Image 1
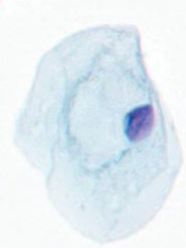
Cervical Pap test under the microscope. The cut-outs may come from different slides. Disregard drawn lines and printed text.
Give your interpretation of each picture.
Interpretation: intermediate squamous cell(s).
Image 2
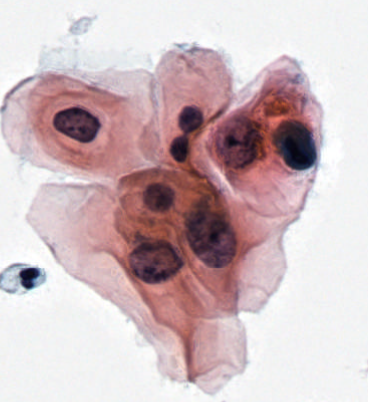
Interpretation: low-grade squamous intraepithelial lesion (LSIL).
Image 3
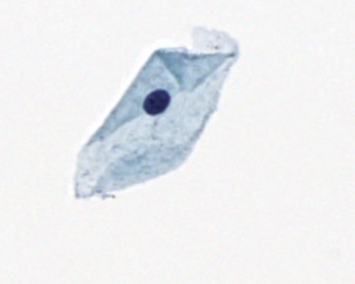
Superficial squamous cell(s). Category: normal cellular component.
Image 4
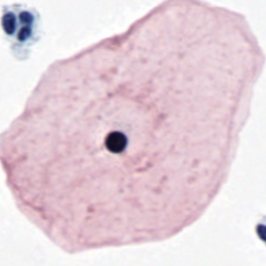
Read as superficial squamous cell(s).
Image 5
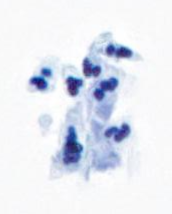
This shows polymorphonuclear neutrophil(s).
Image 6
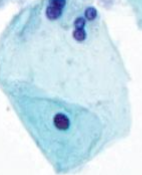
Superficial squamous cell(s).